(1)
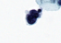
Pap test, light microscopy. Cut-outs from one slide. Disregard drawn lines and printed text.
The finding here is HSIL.
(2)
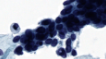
Interpretation: ASC-H.
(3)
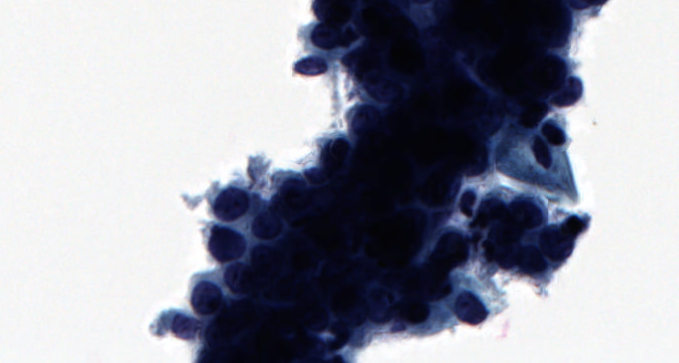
Read as ASC-H.
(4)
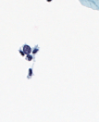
Interpretation: ASC-H.
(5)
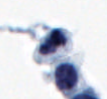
The finding here is neutrophil(s).